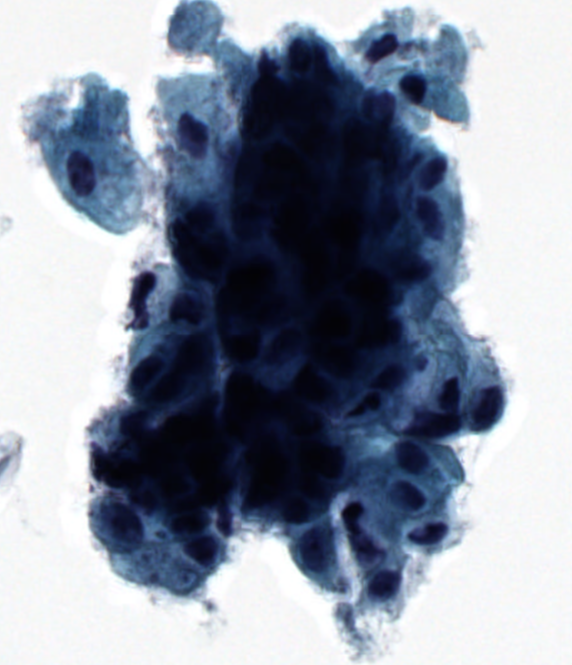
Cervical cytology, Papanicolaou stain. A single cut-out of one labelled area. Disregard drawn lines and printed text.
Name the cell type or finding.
The finding here is ASC-H.